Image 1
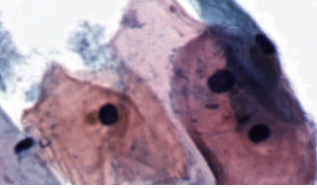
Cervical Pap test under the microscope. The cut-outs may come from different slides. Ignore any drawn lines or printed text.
Finding: superficial squamous cell(s)
Category: normal cellular component
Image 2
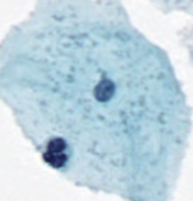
Finding: superficial squamous cell(s)
Category: normal cellular component
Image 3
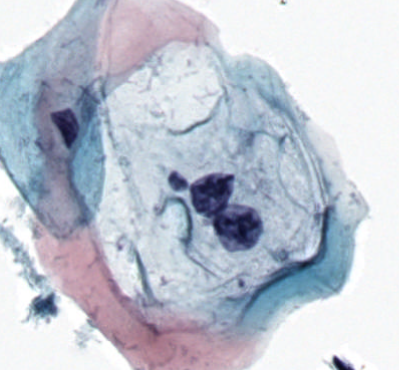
Finding: LSIL
Category: epithelial cell abnormality, squamous
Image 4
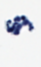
Finding: neutrophil(s)